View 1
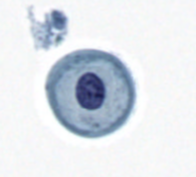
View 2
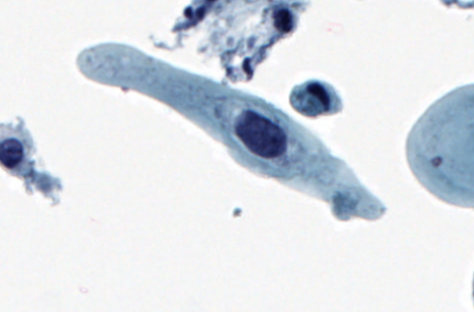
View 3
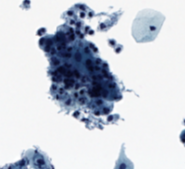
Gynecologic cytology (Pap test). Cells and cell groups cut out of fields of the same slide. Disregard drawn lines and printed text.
{"view_1": "parabasal cell(s)", "view_2": "squamous metaplasia", "view_3": "squamous metaplasia"}